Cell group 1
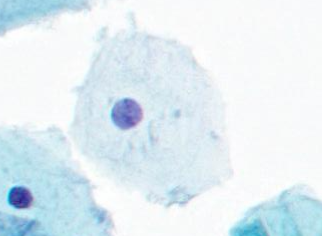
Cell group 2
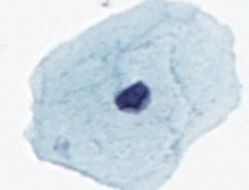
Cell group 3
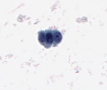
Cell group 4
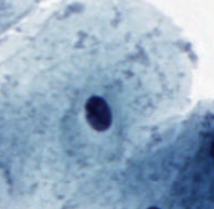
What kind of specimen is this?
Pap test, light microscopy.
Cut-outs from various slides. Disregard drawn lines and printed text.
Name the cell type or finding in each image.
Cell group 1: intermediate squamous cell(s)
Cell group 2: intermediate squamous cell(s)
Cell group 3: endocervical cell(s)
Cell group 4: superficial squamous cell(s)